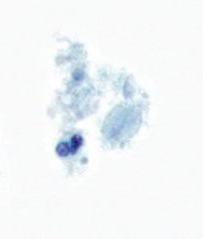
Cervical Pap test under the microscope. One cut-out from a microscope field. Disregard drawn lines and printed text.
Seen here: Trichomonas vaginalis (category: organism).